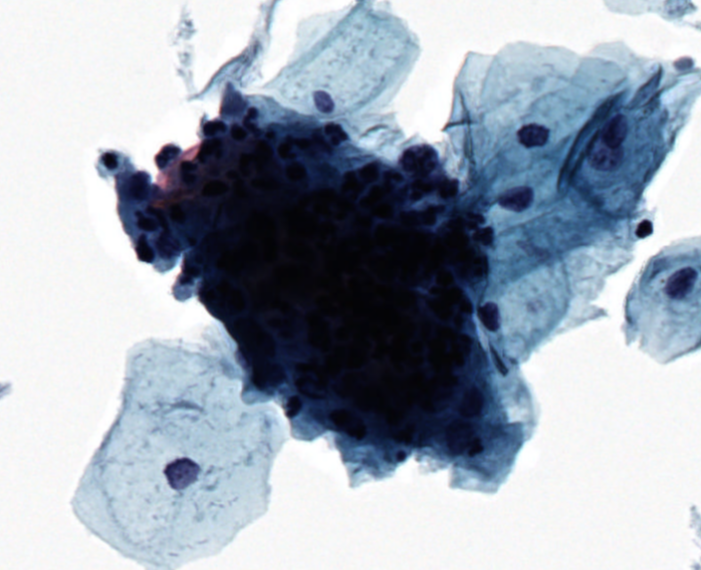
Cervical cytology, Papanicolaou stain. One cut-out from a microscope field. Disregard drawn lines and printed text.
Read as endometrial cells.